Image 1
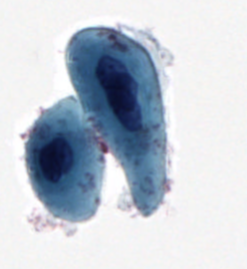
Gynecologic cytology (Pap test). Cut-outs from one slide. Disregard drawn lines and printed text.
Parabasal cell(s).
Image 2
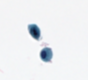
Basal cell(s).
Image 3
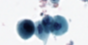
Seen here: squamous metaplasia (category: non-neoplastic finding).
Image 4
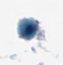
Parabasal cell(s).
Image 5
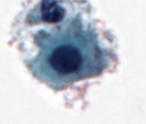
Read as squamous metaplasia.